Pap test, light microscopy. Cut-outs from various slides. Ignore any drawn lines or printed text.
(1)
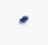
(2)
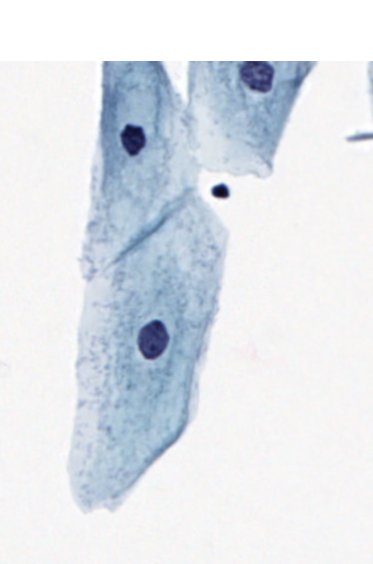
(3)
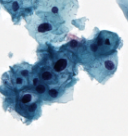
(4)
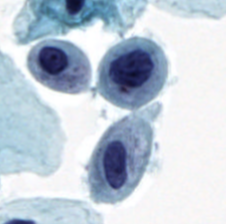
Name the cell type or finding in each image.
Image 1: polymorphonuclear neutrophil(s)
Image 2: intermediate squamous cell(s)
Image 3: low-grade squamous intraepithelial lesion (LSIL)
Image 4: ASC-H